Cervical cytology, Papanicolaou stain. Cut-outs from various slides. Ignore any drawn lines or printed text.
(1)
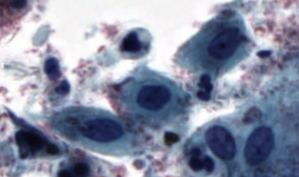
Interpretation: squamous metaplasia.
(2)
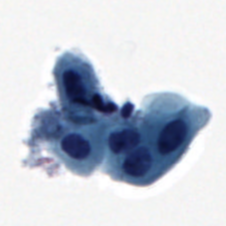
Squamous metaplasia. Category: non-neoplastic finding.
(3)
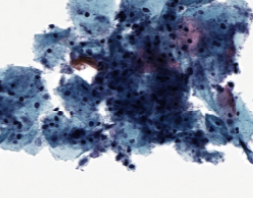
This shows Gardnerella vaginalis (shift in flora suggestive of bacterial vaginosis).